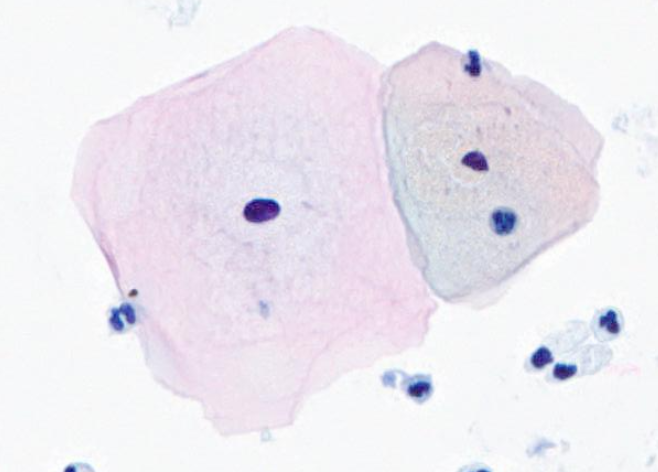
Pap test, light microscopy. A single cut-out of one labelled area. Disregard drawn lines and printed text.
{"finding": "superficial squamous cell(s)", "category": "normal cellular component"}